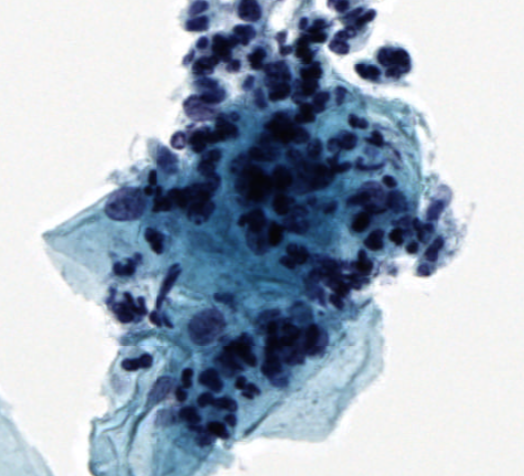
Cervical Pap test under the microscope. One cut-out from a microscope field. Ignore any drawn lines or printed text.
{"finding": "neutrophil(s)"}